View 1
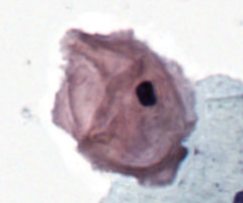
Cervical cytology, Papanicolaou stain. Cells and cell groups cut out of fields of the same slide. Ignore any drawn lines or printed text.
{"finding": "superficial squamous cell(s)", "category": "normal cellular component"}
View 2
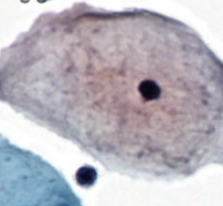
{"finding": "superficial squamous cell(s)", "category": "normal cellular component"}
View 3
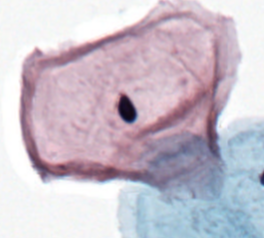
{"finding": "superficial squamous cell(s)", "category": "normal cellular component"}